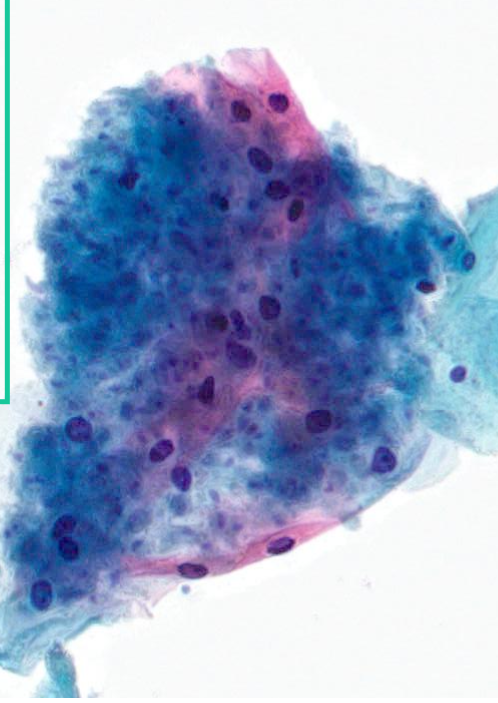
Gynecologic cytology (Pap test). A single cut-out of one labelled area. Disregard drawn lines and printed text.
Finding: Trichomonas vaginalis
Category: organism